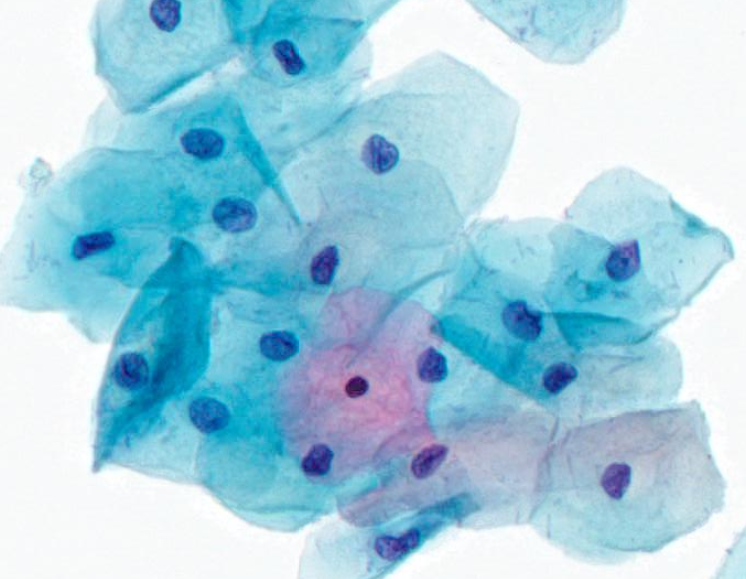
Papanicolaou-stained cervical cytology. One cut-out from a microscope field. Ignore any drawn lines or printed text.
This shows intermediate squamous cell(s).